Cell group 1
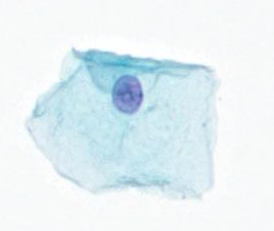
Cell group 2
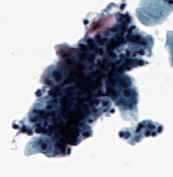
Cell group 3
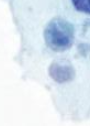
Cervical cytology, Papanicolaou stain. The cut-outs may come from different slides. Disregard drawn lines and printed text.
{"cell_group_1": "intermediate squamous cell(s)", "cell_group_2": "squamous cell(s) with repair", "cell_group_3": "Trichomonas vaginalis"}